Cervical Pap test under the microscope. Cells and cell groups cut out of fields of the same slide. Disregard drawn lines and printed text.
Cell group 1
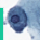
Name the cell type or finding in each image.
Parabasal cell(s).
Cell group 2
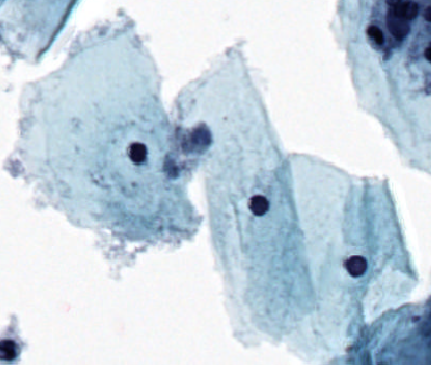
Read as superficial squamous cell(s).
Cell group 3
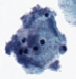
Read as Gardnerella vaginalis (shift in flora suggestive of bacterial vaginosis).
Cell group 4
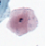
Read as superficial squamous cell(s).
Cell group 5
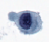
Read as high-grade squamous intraepithelial lesion (HSIL).
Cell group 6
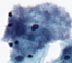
Interpretation: Gardnerella vaginalis (shift in flora suggestive of bacterial vaginosis).